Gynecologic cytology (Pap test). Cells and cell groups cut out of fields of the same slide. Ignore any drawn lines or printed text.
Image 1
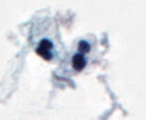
Polymorphonuclear neutrophil(s).
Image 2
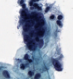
The finding here is atypical endocervical cells, favor neoplastic.
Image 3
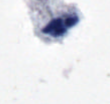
Interpretation: polymorphonuclear neutrophil(s).
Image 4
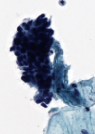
The finding here is adenocarcinoma, not otherwise specified.
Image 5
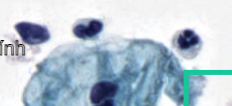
Read as polymorphonuclear neutrophil(s).